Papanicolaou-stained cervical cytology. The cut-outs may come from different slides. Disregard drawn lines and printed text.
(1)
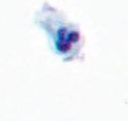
The finding here is polymorphonuclear neutrophil(s).
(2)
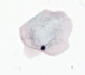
This shows superficial squamous cell(s).
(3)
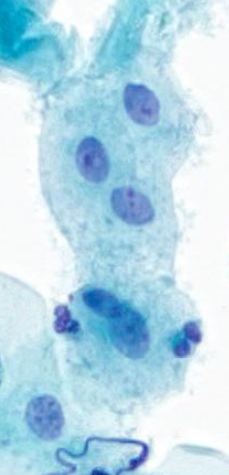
Squamous metaplasia.
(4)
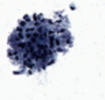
The finding here is polymorphonuclear neutrophil(s).